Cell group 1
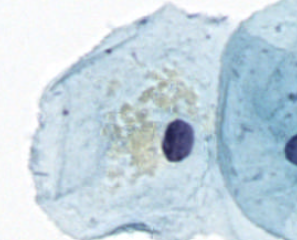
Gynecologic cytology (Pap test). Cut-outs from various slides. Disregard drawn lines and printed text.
The finding here is intermediate squamous cell(s).
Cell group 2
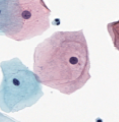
Seen here: superficial squamous cell(s) (category: normal cellular component).
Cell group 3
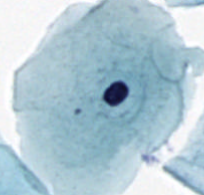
The finding here is superficial squamous cell(s).
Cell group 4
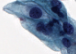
Atypical squamous cells of undetermined significance (ASC-US). Category: epithelial cell abnormality, squamous.
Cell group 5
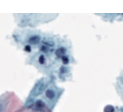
This shows Trichomonas vaginalis.
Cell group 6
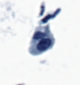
The finding here is ASC-H.
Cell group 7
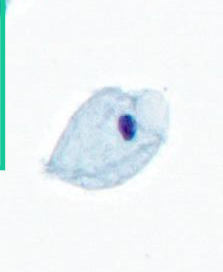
This shows superficial squamous cell(s).
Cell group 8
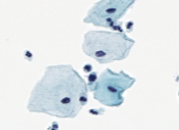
Interpretation: intermediate squamous cell(s).